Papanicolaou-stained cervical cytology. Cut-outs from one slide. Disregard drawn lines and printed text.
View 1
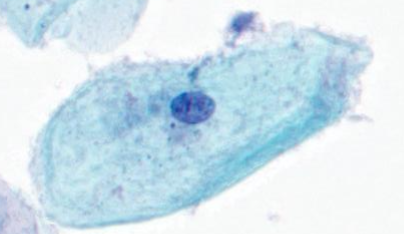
{"finding": "Gardnerella vaginalis", "category": "organism"}
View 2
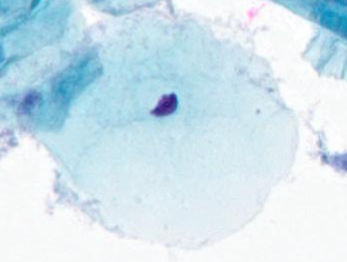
{"finding": "superficial squamous cell(s)", "category": "normal cellular component"}
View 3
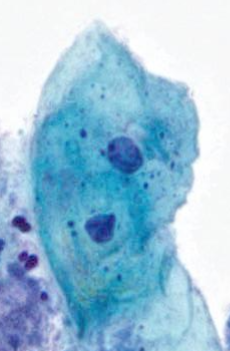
{"finding": "intermediate squamous cell(s)", "category": "normal cellular component"}